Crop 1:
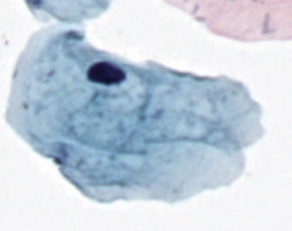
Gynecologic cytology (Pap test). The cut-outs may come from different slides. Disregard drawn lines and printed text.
Superficial squamous cell(s).
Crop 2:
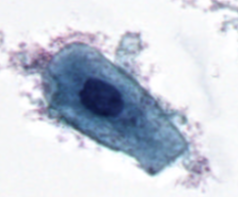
Parabasal cell(s). Category: normal cellular component.
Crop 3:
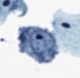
This shows shift in flora suggestive of bacterial vaginosis.